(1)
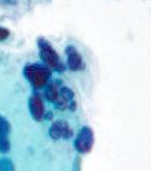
Papanicolaou-stained cervical cytology.
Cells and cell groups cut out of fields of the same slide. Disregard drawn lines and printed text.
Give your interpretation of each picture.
The finding here is neutrophil(s).
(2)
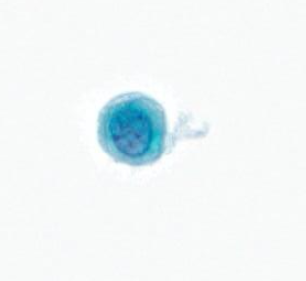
Squamous metaplasia. Category: non-neoplastic finding.
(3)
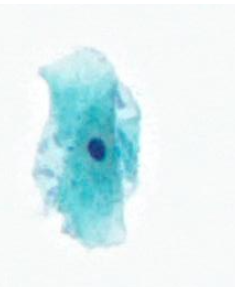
Interpretation: superficial squamous cell(s).